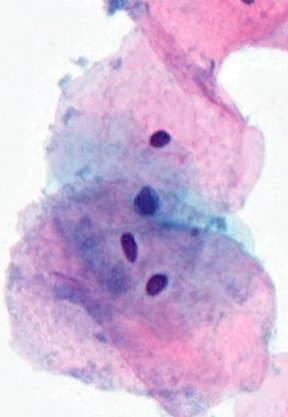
Papanicolaou-stained cervical cytology.
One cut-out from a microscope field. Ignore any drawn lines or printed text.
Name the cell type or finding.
Interpretation: superficial squamous cell(s).